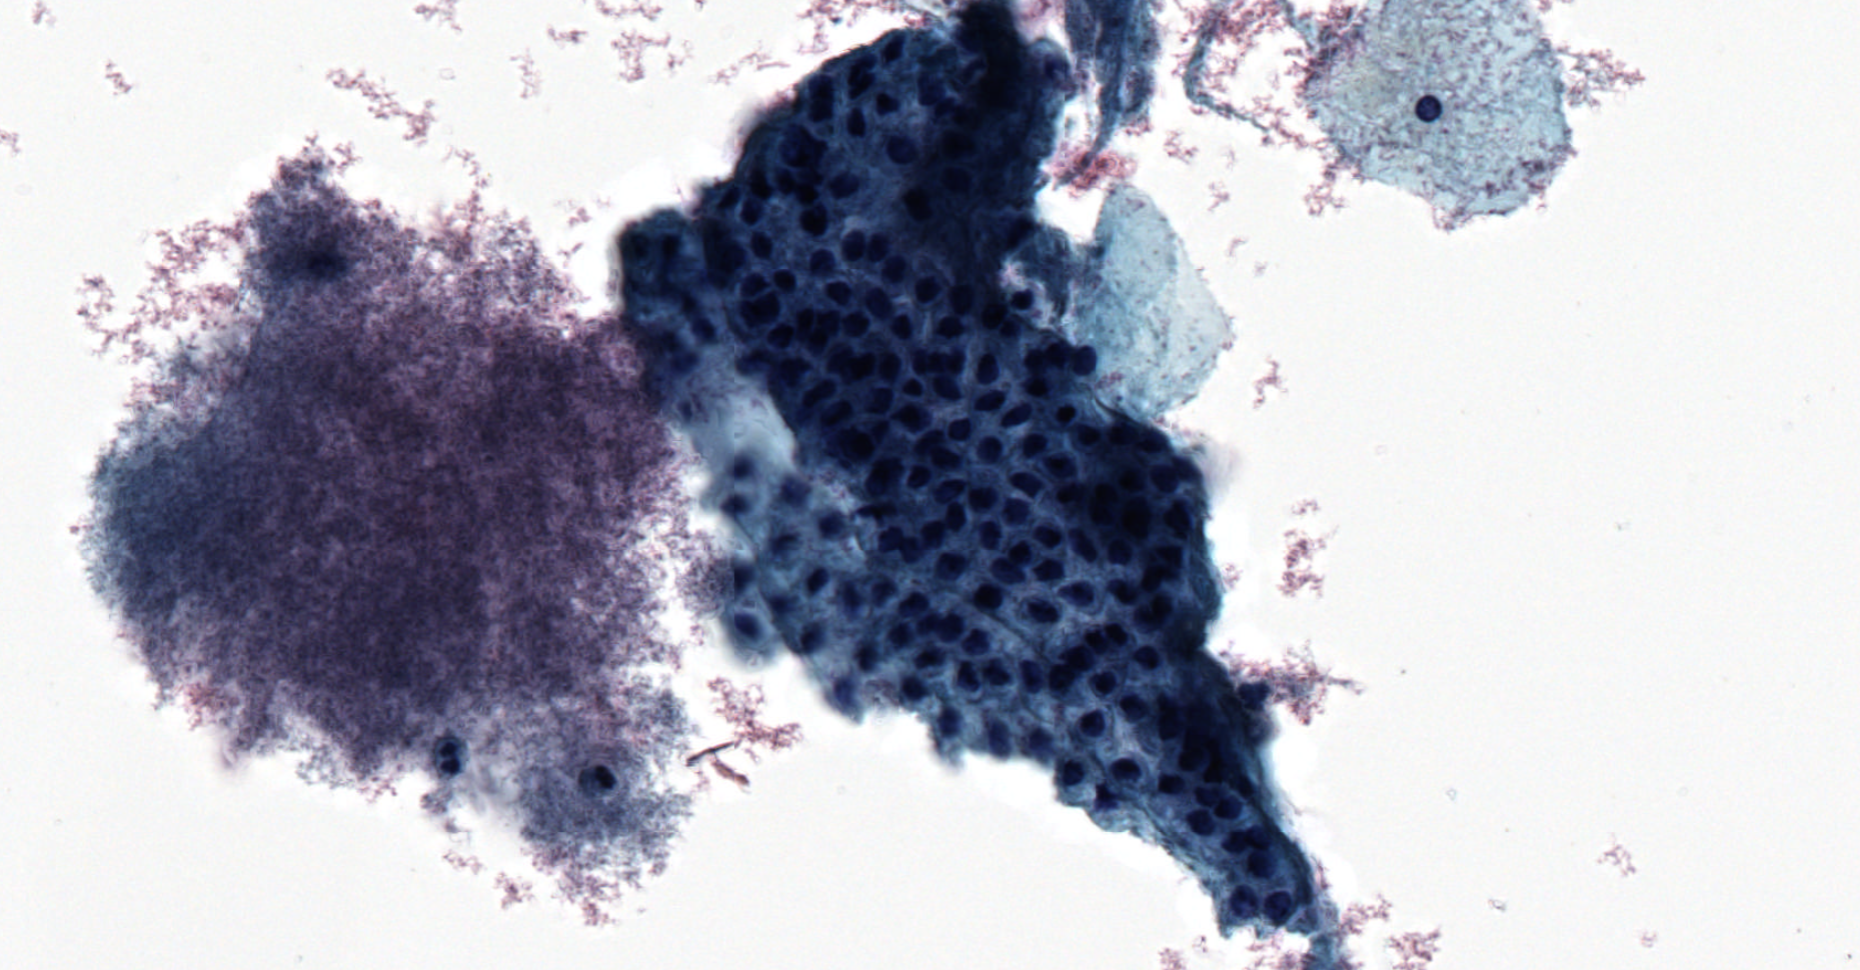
Cervical Pap test under the microscope.
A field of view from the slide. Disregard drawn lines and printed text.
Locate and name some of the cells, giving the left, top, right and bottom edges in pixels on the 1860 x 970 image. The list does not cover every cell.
- left=566, top=0, right=1300, bottom=970: endocervical glandular cell(s)
- left=1304, top=46, right=1669, bottom=279: intermediate squamous cell(s)